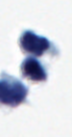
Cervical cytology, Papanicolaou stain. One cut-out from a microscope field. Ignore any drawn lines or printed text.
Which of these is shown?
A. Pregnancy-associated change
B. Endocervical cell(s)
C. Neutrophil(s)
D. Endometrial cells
C. Neutrophil(s)